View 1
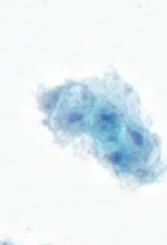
Pap test, light microscopy.
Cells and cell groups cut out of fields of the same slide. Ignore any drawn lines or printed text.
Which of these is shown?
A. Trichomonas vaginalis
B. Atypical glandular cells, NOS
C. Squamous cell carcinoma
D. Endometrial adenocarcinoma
A. Trichomonas vaginalis
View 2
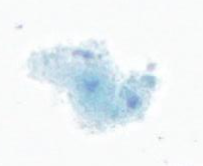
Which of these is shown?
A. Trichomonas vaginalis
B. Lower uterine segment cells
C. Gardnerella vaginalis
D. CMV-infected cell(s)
A. Trichomonas vaginalis
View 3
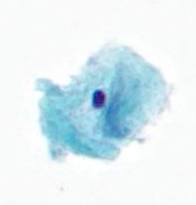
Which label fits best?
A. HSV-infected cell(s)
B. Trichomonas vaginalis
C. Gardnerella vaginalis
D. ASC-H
B. Trichomonas vaginalis